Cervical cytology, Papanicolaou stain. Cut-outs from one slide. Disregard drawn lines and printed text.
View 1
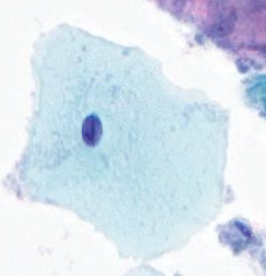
The finding here is intermediate squamous cell(s).
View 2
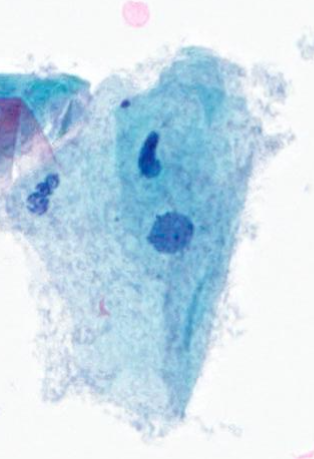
Interpretation: Gardnerella vaginalis.
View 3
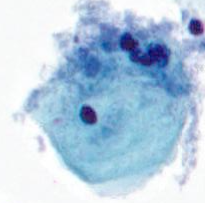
Gardnerella vaginalis. Category: organism.
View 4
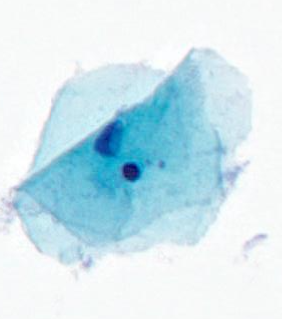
This shows superficial squamous cell(s).
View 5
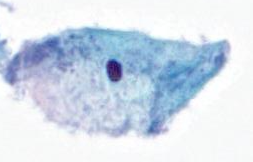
Interpretation: Gardnerella vaginalis.
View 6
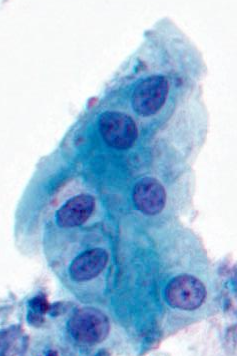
Read as parabasal cell(s).
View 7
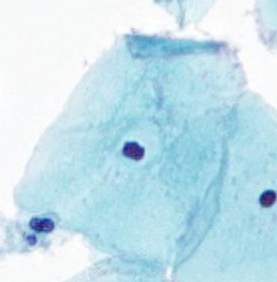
Superficial squamous cell(s). Category: normal cellular component.
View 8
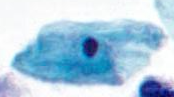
Intermediate squamous cell(s).